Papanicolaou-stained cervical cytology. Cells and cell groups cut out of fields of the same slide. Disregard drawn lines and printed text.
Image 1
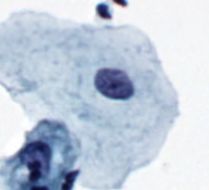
Intermediate squamous cell(s).
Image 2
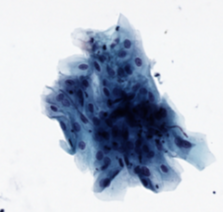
Seen here: Candida spp. (category: organism).
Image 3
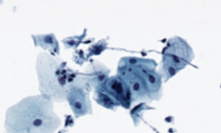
Read as Candida spp.
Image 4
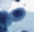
Squamous metaplasia.
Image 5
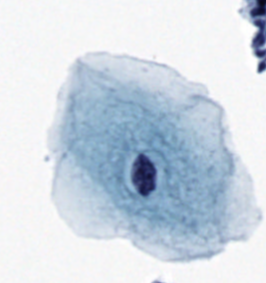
The finding here is intermediate squamous cell(s).
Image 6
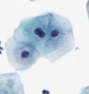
Interpretation: intermediate squamous cell(s).
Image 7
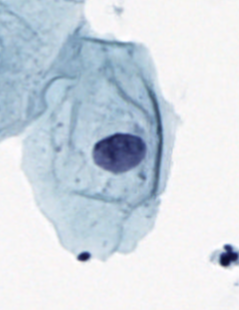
The finding here is ASC-US.
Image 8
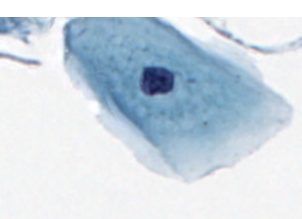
This shows intermediate squamous cell(s).